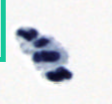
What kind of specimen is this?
Gynecologic cytology (Pap test).
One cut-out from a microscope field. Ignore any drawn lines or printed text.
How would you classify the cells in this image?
This shows polymorphonuclear neutrophil(s).